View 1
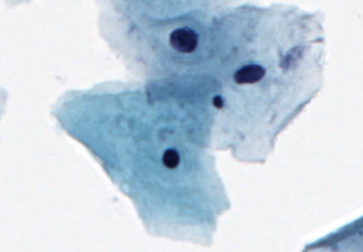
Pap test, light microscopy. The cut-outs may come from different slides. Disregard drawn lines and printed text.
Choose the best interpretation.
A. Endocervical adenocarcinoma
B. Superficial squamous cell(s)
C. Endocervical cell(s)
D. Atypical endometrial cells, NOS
B. Superficial squamous cell(s)
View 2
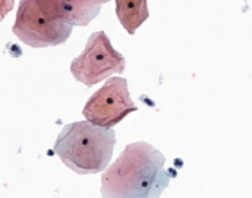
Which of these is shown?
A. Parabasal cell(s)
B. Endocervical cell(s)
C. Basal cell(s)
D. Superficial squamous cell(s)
D. Superficial squamous cell(s)
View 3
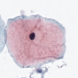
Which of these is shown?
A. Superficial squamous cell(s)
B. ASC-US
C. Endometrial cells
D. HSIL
A. Superficial squamous cell(s)